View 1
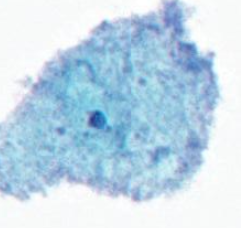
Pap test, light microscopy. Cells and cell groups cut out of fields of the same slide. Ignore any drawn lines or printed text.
The finding here is Gardnerella vaginalis (shift in flora suggestive of bacterial vaginosis).
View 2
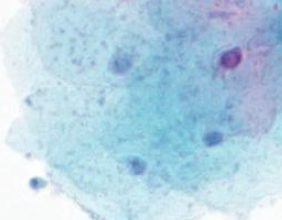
Superficial squamous cell(s).
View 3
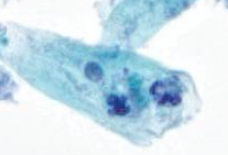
Superficial squamous cell(s).
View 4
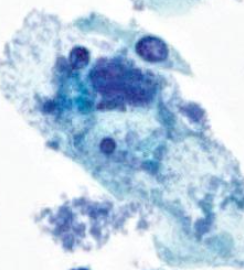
Interpretation: Gardnerella vaginalis (shift in flora suggestive of bacterial vaginosis).